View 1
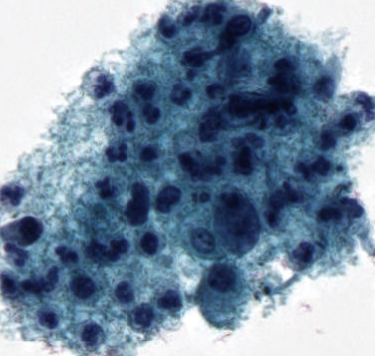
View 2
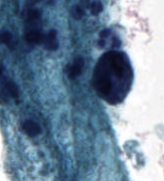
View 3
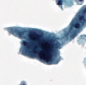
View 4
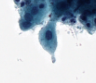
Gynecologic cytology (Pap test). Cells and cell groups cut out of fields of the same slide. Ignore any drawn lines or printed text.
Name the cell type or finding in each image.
View 1: atypical squamous cells, cannot exclude HSIL (ASC-H)
View 2: atypical squamous cells, cannot exclude HSIL (ASC-H)
View 3: low-grade squamous intraepithelial lesion (LSIL)
View 4: squamous metaplasia